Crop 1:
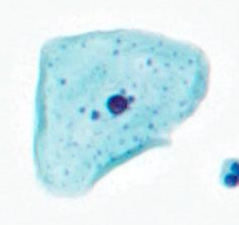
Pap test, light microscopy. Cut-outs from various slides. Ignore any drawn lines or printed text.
Seen here: superficial squamous cell(s) (category: normal cellular component).
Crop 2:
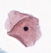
Interpretation: superficial squamous cell(s).
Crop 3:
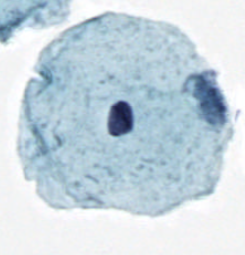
Seen here: intermediate squamous cell(s) (category: normal cellular component).
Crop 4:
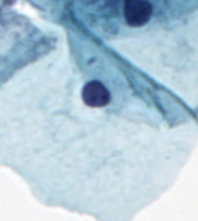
Read as superficial squamous cell(s).
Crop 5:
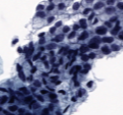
This shows endocervical glandular cell(s).